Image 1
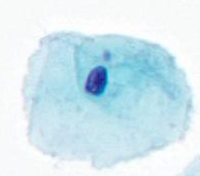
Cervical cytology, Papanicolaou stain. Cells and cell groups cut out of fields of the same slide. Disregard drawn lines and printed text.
Interpretation: intermediate squamous cell(s).
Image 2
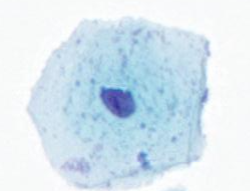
The finding here is intermediate squamous cell(s).
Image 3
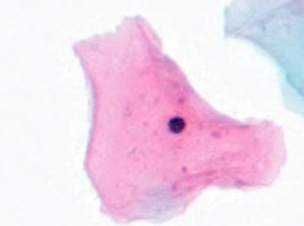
Read as superficial squamous cell(s).
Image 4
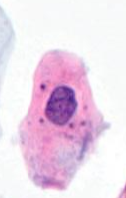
Read as atypical squamous cells of undetermined significance (ASC-US).
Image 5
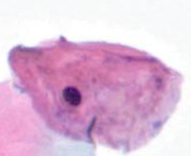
This shows superficial squamous cell(s).